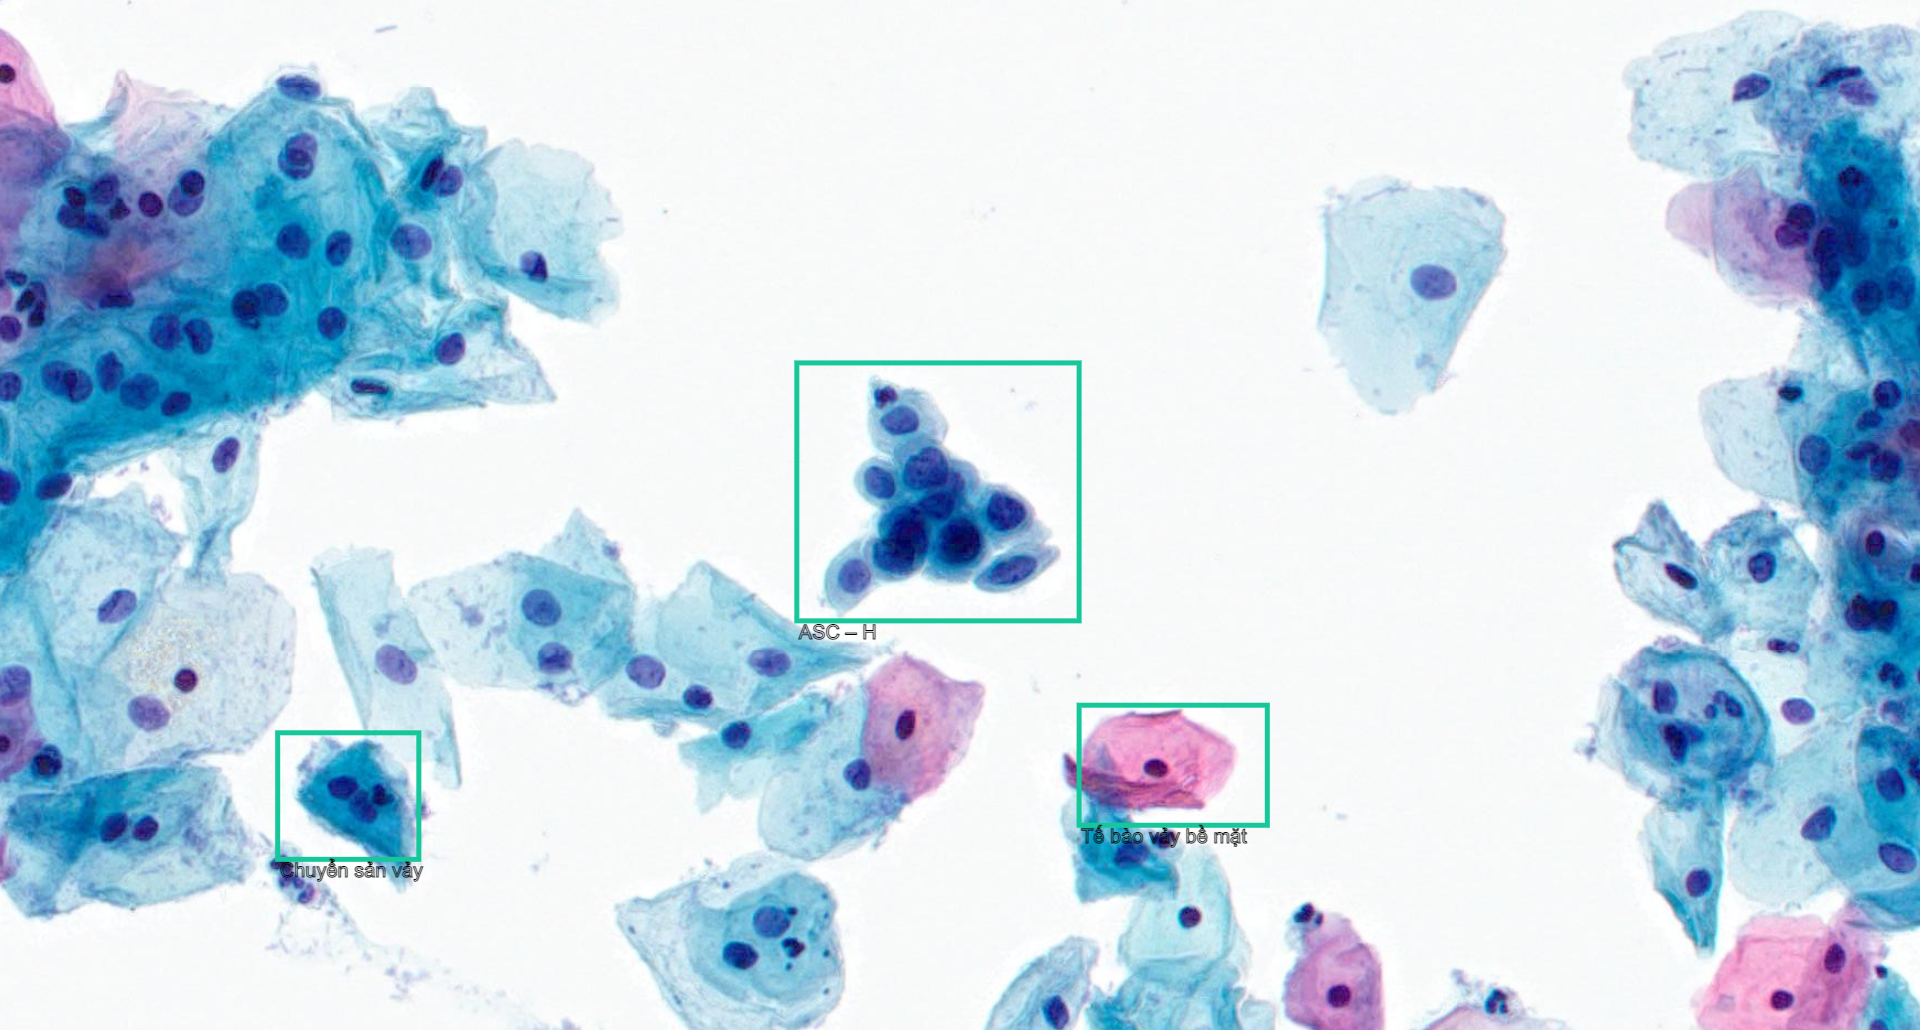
Papanicolaou-stained cervical cytology.
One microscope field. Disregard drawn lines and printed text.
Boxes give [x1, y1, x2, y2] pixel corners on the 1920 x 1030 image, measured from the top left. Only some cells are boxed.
Squamous metaplasia at [278, 733, 419, 859]
ASC-H at [729, 275, 1128, 674]
ASC-H at [797, 363, 1079, 621]
Superficial squamous cell(s) at [821, 668, 974, 783]
Superficial squamous cell(s) at [1051, 685, 1284, 852]
Superficial squamous cell(s) at [1079, 705, 1267, 825]
Superficial squamous cell(s) at [1592, 496, 1760, 647]